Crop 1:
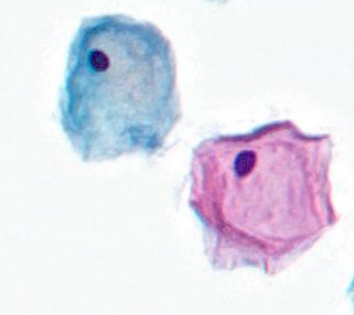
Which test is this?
Cervical cytology, Papanicolaou stain.
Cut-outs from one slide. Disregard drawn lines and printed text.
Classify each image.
This shows superficial squamous cell(s).
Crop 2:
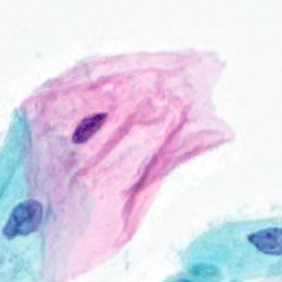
Read as LSIL.
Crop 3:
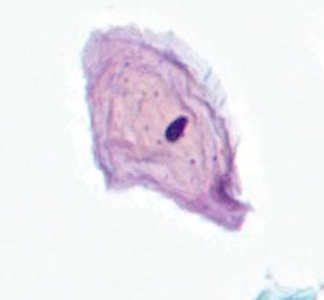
Superficial squamous cell(s).
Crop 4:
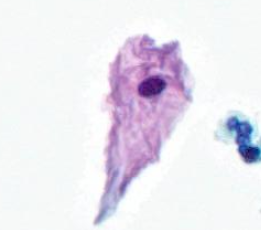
This shows superficial squamous cell(s).
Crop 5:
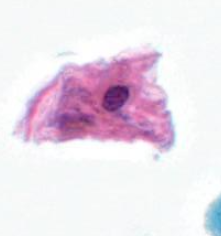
The finding here is ASC-US.
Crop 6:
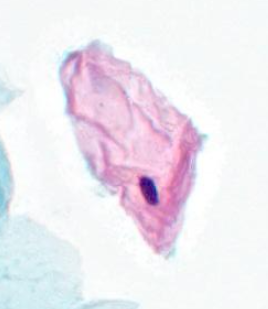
Superficial squamous cell(s). Category: normal cellular component.